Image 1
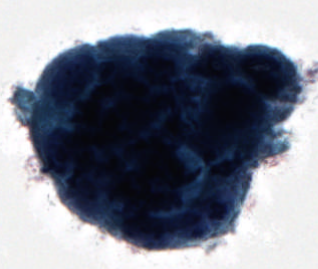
Pap test, light microscopy.
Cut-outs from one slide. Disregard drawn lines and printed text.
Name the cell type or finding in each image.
This shows atypical glandular cells, NOS.
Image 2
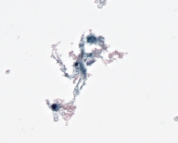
Read as fungal organisms morphologically consistent with Candida spp.
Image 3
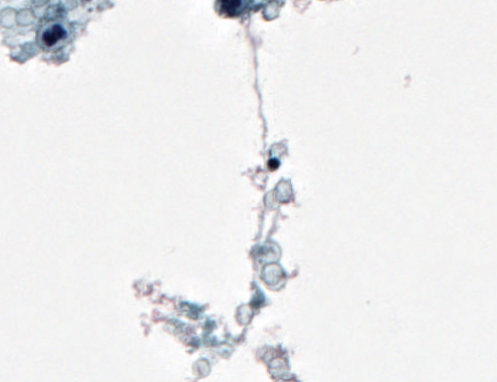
Seen here: fungal organisms morphologically consistent with Candida spp. (category: organism).
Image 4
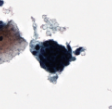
This shows atypical glandular cells, NOS.
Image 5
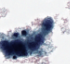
Adenocarcinoma, not otherwise specified. Category: epithelial cell abnormality, glandular.
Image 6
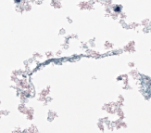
The finding here is fungal organisms morphologically consistent with Candida spp.